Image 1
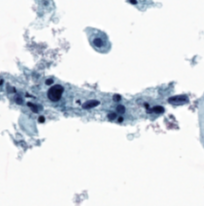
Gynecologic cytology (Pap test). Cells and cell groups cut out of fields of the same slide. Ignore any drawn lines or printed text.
Finding: atypical endocervical cells, not otherwise specified
Category: epithelial cell abnormality, glandular
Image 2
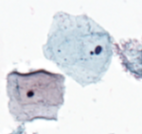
Finding: superficial squamous cell(s)
Category: normal cellular component
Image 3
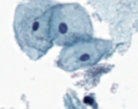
Finding: intermediate squamous cell(s)
Category: normal cellular component